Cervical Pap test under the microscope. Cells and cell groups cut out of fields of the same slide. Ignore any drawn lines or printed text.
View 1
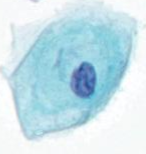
{"finding": "intermediate squamous cell(s)", "category": "normal cellular component"}
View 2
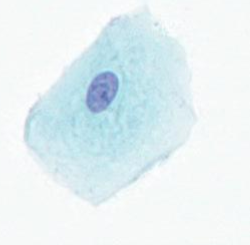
{"finding": "intermediate squamous cell(s)", "category": "normal cellular component"}
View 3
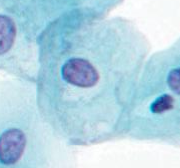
{"finding": "intermediate squamous cell(s)", "category": "normal cellular component"}
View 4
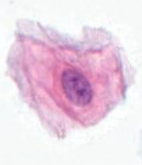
{"finding": "keratotic change", "category": "non-neoplastic finding"}
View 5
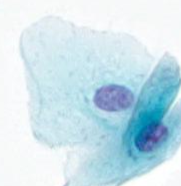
{"finding": "intermediate squamous cell(s)", "category": "normal cellular component"}
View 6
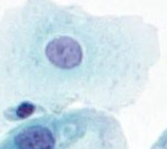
{"finding": "intermediate squamous cell(s)", "category": "normal cellular component"}